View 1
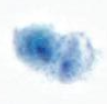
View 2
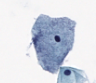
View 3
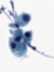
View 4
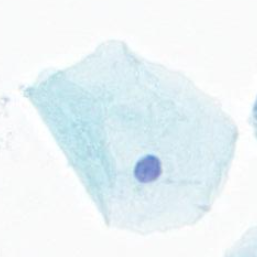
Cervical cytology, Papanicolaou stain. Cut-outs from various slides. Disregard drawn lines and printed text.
View 1: Trichomonas vaginalis
View 2: Gardnerella vaginalis
View 3: squamous metaplasia
View 4: intermediate squamous cell(s)